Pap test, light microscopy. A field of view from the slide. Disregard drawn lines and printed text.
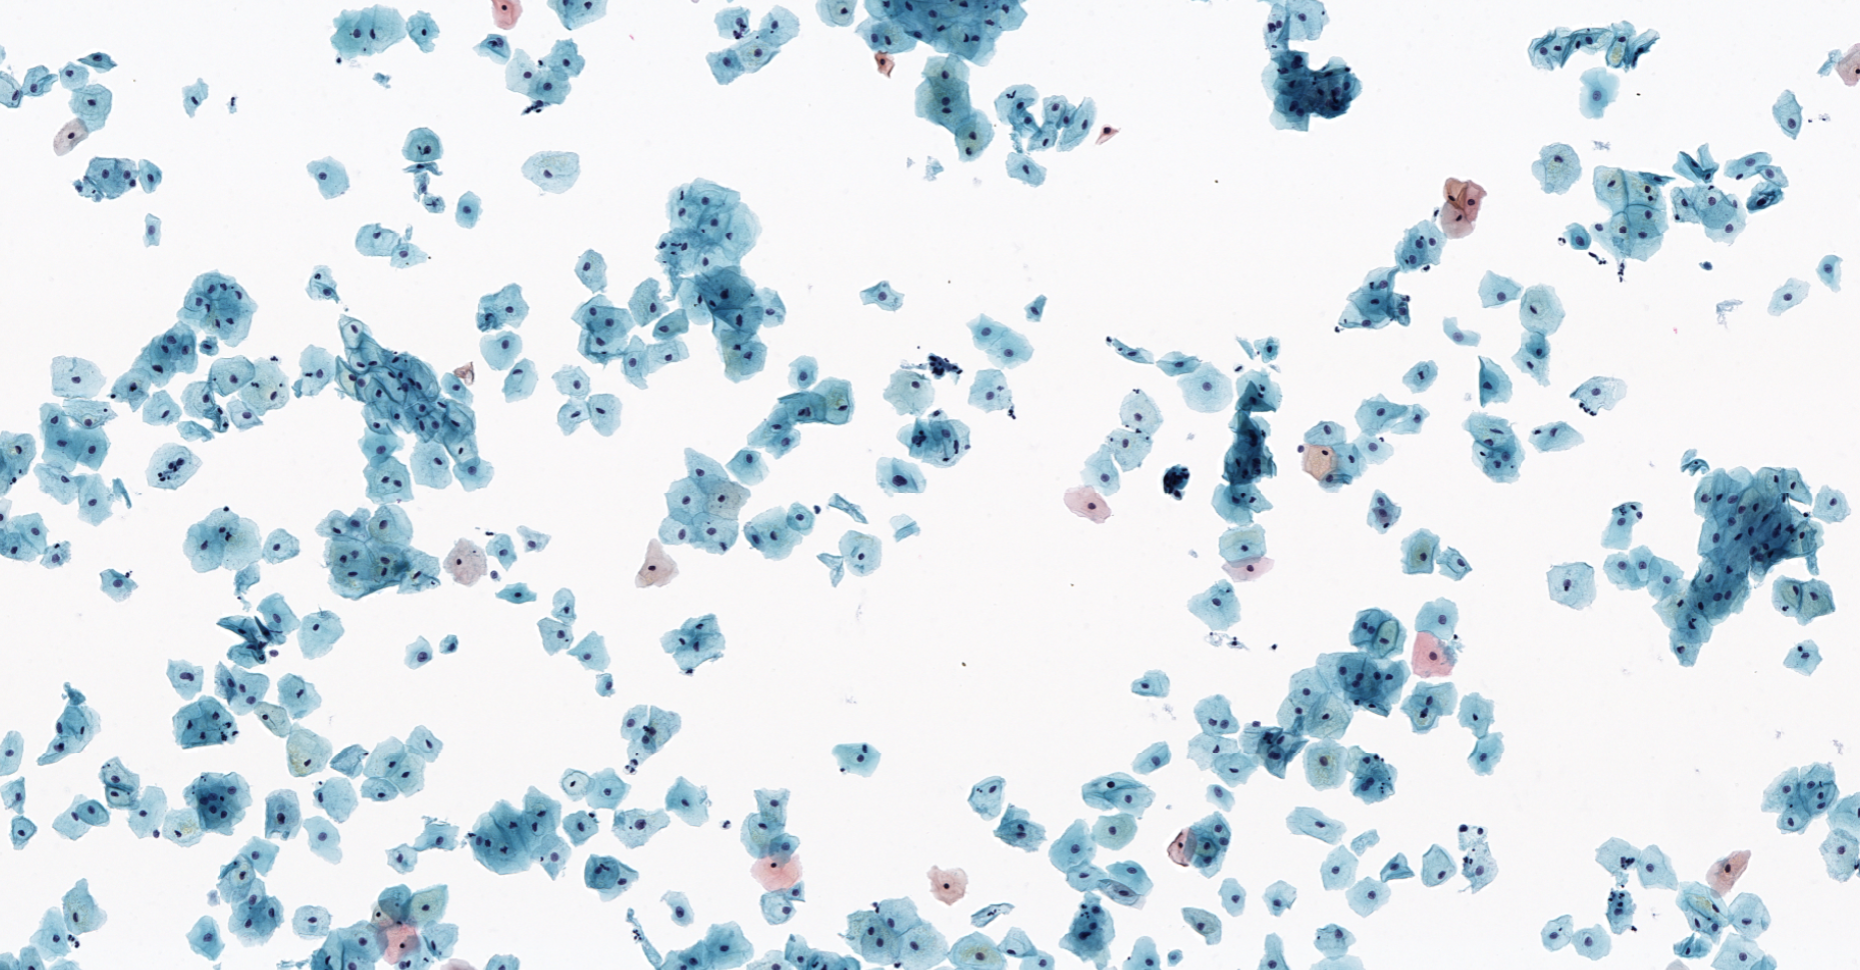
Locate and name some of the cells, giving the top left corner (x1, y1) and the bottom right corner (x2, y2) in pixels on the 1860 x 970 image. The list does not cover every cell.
- x1=846, y1=427, x2=977, y2=532: ASC-US